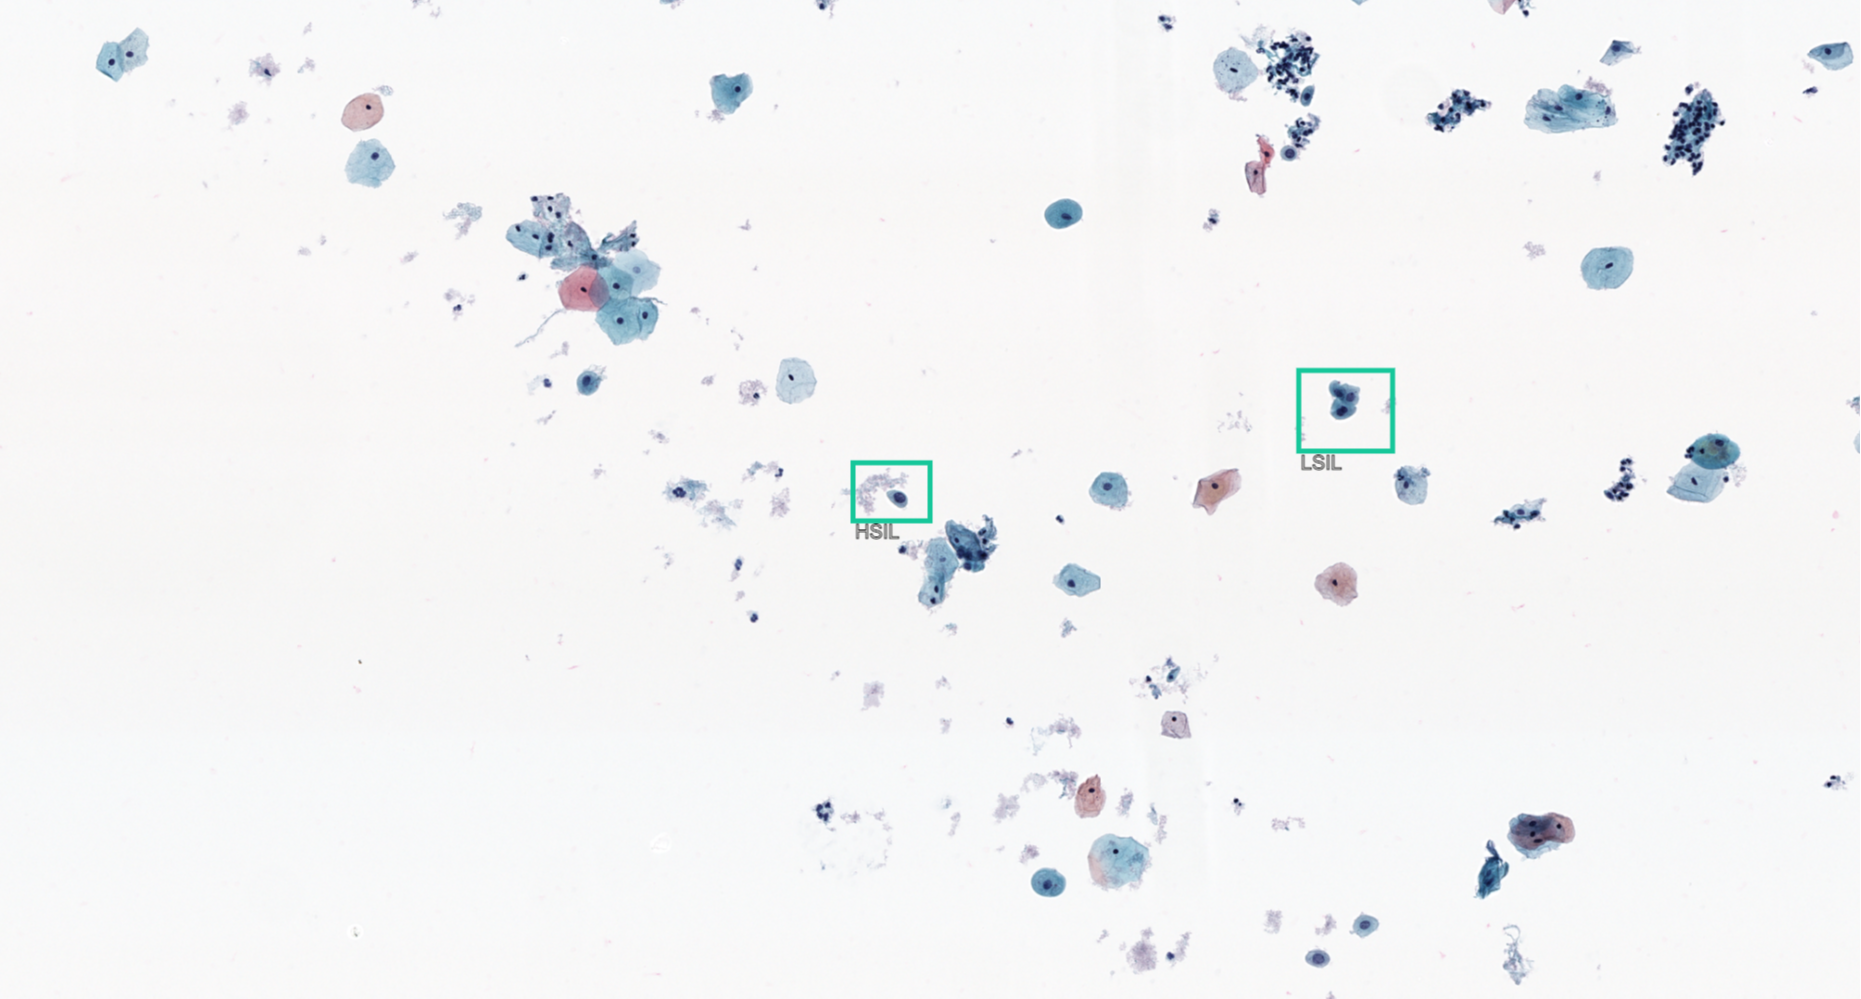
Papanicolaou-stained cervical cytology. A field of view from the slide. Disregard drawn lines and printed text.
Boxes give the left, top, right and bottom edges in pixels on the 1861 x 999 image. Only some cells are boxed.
1. Intermediate squamous cell(s): left=535, top=210, right=738, bottom=375
2. HSIL: left=854, top=463, right=931, bottom=521
3. LSIL: left=1299, top=371, right=1393, bottom=452
4. Neutrophil(s): left=1570, top=436, right=1657, bottom=522